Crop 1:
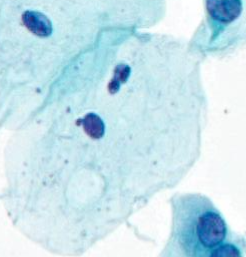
Papanicolaou-stained cervical cytology.
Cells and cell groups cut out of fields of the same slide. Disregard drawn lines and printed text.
ASC-US.
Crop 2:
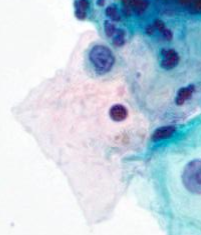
The finding here is superficial squamous cell(s).
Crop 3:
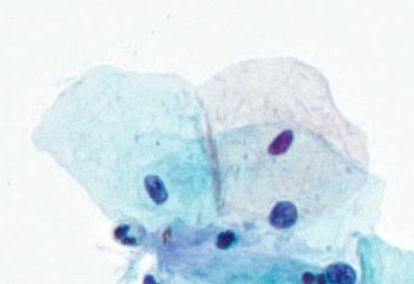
This shows superficial squamous cell(s).
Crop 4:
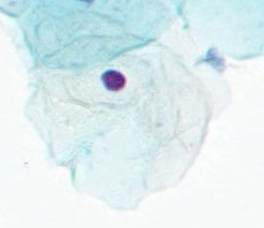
Read as superficial squamous cell(s).